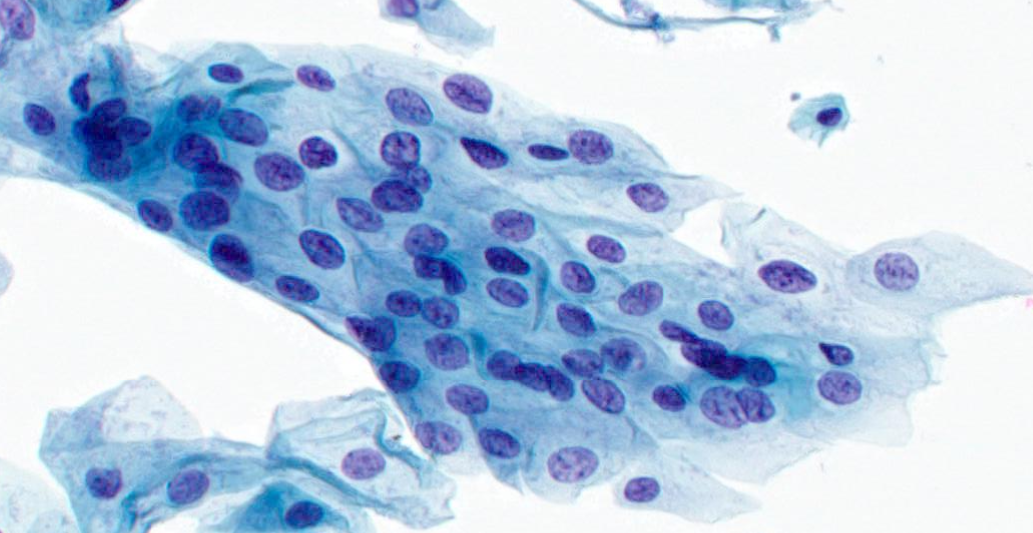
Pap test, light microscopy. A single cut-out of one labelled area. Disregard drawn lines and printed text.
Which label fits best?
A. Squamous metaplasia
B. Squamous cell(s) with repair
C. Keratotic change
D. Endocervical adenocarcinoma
A. Squamous metaplasia